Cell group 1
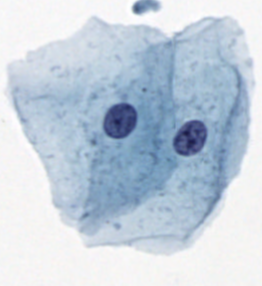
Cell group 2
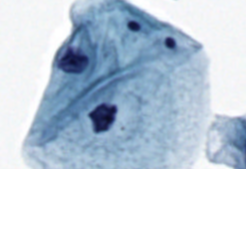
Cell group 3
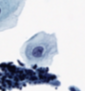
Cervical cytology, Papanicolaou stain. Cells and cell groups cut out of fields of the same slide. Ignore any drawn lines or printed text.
Cell group 1: intermediate squamous cell(s)
Cell group 2: intermediate squamous cell(s)
Cell group 3: intermediate squamous cell(s)